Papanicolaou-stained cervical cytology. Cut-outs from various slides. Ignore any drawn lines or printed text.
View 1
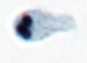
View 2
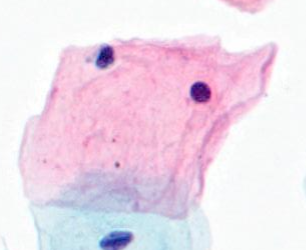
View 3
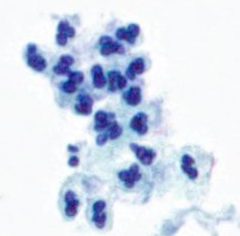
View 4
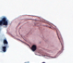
View 1: polymorphonuclear neutrophil(s)
View 2: superficial squamous cell(s)
View 3: polymorphonuclear neutrophil(s)
View 4: superficial squamous cell(s)